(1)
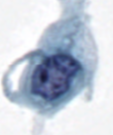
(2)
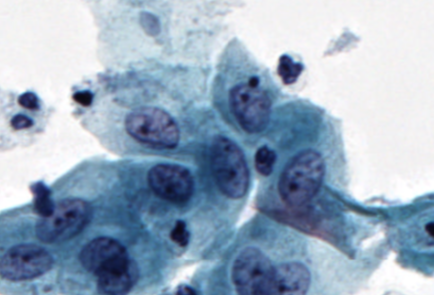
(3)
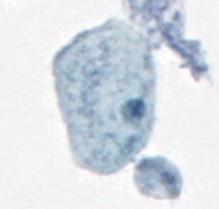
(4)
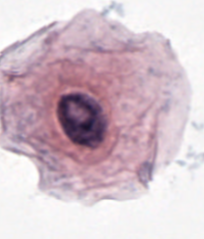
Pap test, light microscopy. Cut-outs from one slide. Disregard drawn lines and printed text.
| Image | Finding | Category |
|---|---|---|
| 1 | intermediate squamous cell(s) | normal cellular component |
| 2 | squamous metaplasia | non-neoplastic finding |
| 3 | superficial squamous cell(s) | normal cellular component |
| 4 | ASC-US | epithelial cell abnormality, squamous |